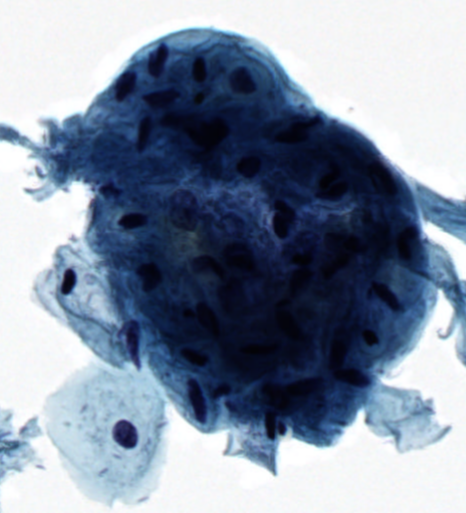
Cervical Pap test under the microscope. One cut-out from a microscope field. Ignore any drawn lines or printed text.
{"finding": "squamous cell(s) with repair", "category": "non-neoplastic finding"}